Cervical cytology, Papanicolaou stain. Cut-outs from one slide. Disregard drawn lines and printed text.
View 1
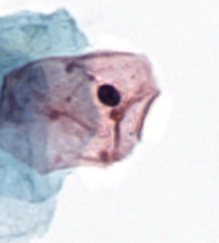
{"finding": "superficial squamous cell(s)", "category": "normal cellular component"}
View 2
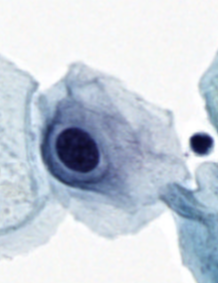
{"finding": "ASC-US", "category": "epithelial cell abnormality, squamous"}
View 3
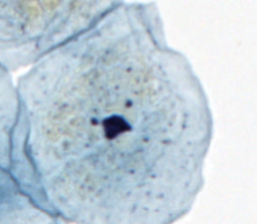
{"finding": "superficial squamous cell(s)", "category": "normal cellular component"}
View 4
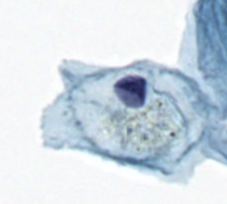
{"finding": "intermediate squamous cell(s)", "category": "normal cellular component"}
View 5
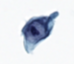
{"finding": "ASC-US", "category": "epithelial cell abnormality, squamous"}
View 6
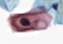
{"finding": "LSIL", "category": "epithelial cell abnormality, squamous"}